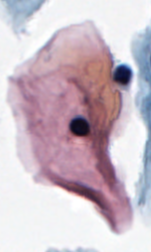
Pap test, light microscopy.
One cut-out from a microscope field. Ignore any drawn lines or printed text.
Interpretation: superficial squamous cell(s).